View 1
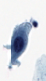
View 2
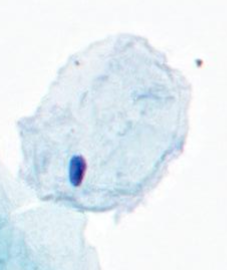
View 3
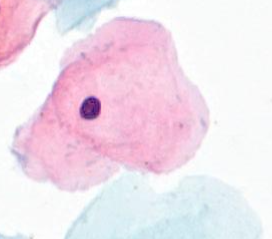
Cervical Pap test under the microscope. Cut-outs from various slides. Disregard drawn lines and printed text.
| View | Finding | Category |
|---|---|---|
| 1 | atypical squamous cells, cannot exclude HSIL (ASC-H) | epithelial cell abnormality, squamous |
| 2 | superficial squamous cell(s) | normal cellular component |
| 3 | superficial squamous cell(s) | normal cellular component |